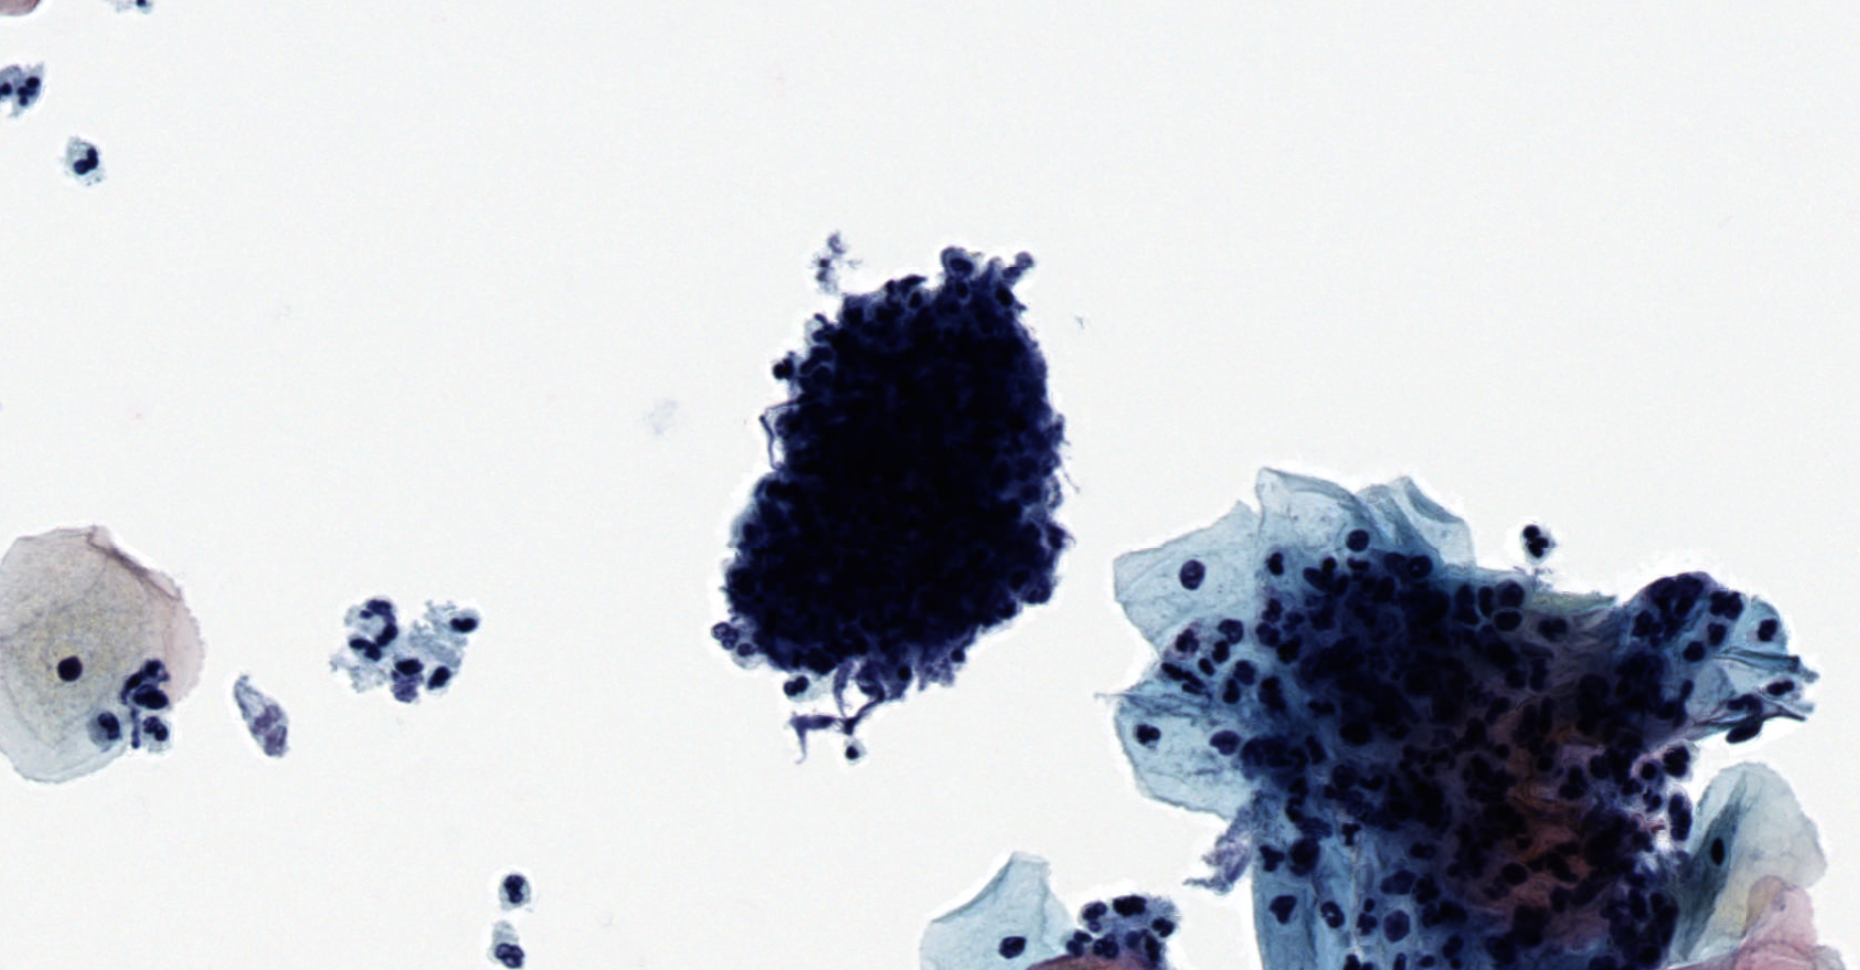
Pap test, light microscopy.
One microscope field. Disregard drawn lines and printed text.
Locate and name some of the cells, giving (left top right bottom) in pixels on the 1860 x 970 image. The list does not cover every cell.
1. Superficial squamous cell(s): (0 495 325 801)
2. Intermediate squamous cell(s): (1099 496 1301 674)